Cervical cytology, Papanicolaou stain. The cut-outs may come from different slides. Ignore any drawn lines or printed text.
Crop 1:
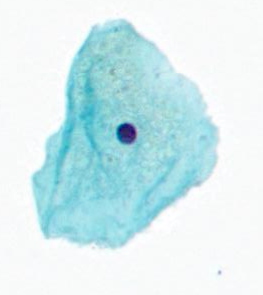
Superficial squamous cell(s). Category: normal cellular component.
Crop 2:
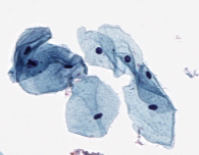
Interpretation: intermediate squamous cell(s).
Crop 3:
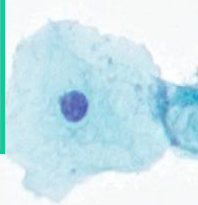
ASC-US. Category: epithelial cell abnormality, squamous.